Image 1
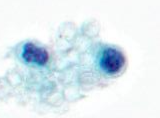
Gynecologic cytology (Pap test).
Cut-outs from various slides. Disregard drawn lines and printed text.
Finding: neutrophil(s)
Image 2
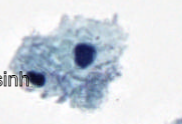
Finding: intermediate squamous cell(s)
Category: normal cellular component
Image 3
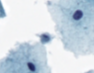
Finding: Trichomonas vaginalis
Category: organism
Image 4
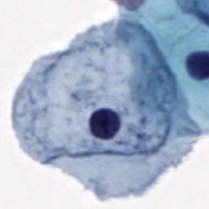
Finding: intermediate squamous cell(s)
Category: normal cellular component
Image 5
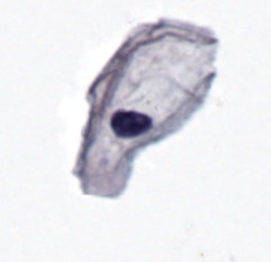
Finding: superficial squamous cell(s)
Category: normal cellular component
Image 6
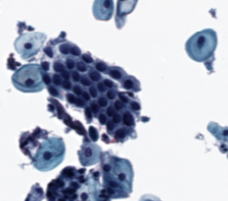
Finding: endocervical glandular cell(s)
Category: normal cellular component
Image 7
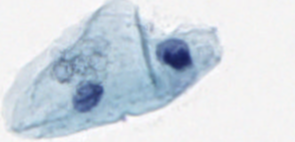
Finding: intermediate squamous cell(s)
Category: normal cellular component
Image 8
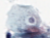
Finding: squamous cell(s) with a perinuclear halo